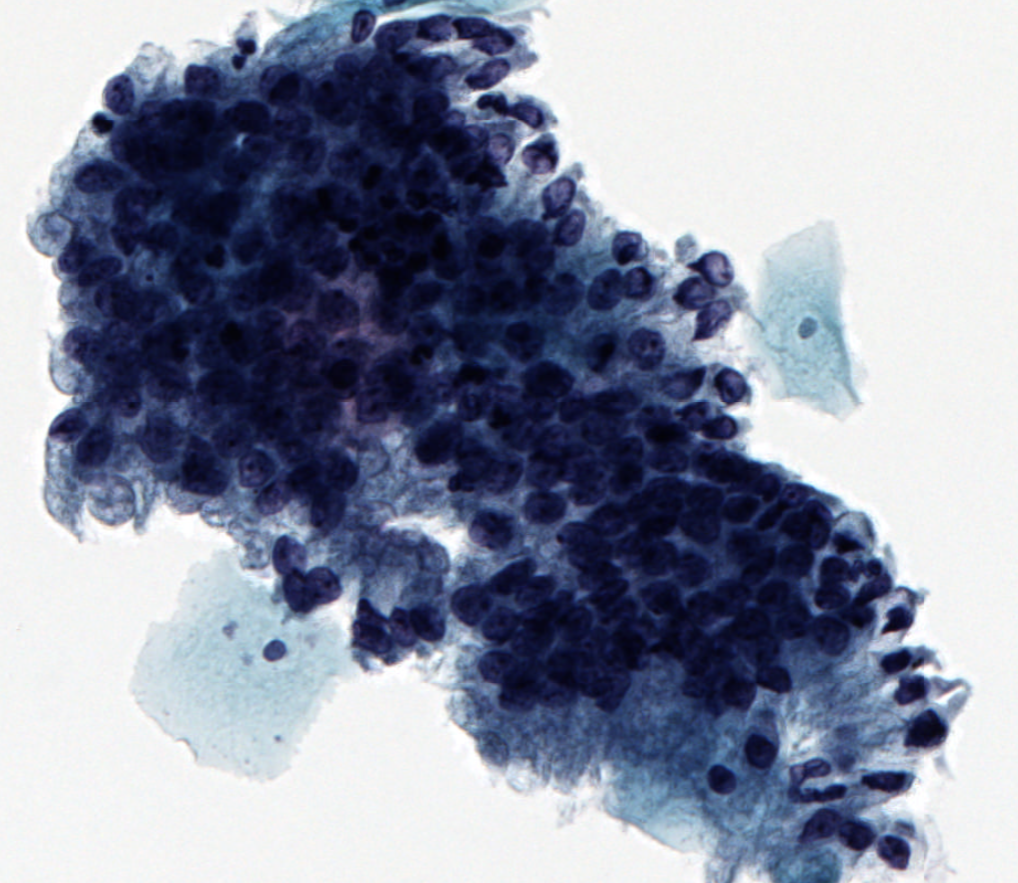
Cervical cytology, Papanicolaou stain.
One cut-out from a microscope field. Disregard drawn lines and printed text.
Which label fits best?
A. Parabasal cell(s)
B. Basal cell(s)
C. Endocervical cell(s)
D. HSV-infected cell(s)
C. Endocervical cell(s)